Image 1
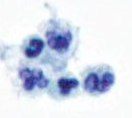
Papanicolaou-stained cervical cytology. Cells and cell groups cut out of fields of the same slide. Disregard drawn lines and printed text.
Finding: polymorphonuclear neutrophil(s)
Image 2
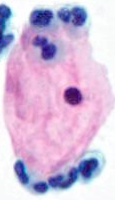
Finding: superficial squamous cell(s)
Category: normal cellular component
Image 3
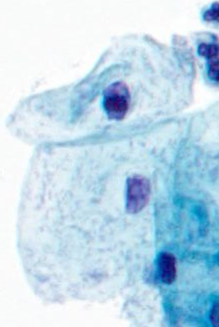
Finding: intermediate squamous cell(s)
Category: normal cellular component
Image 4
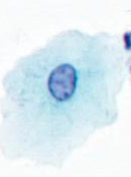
Finding: intermediate squamous cell(s)
Category: normal cellular component
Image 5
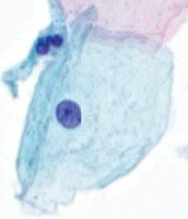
Finding: intermediate squamous cell(s)
Category: normal cellular component